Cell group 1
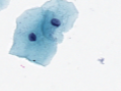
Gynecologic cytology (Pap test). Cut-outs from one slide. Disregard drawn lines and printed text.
Finding: intermediate squamous cell(s)
Category: normal cellular component
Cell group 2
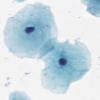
Finding: intermediate squamous cell(s)
Category: normal cellular component
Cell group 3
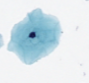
Finding: intermediate squamous cell(s)
Category: normal cellular component
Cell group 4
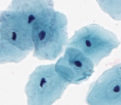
Finding: intermediate squamous cell(s)
Category: normal cellular component
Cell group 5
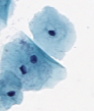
Finding: intermediate squamous cell(s)
Category: normal cellular component